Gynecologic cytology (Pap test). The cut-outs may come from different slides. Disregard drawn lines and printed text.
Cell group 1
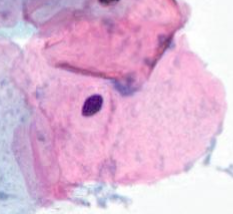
Finding: superficial squamous cell(s)
Category: normal cellular component
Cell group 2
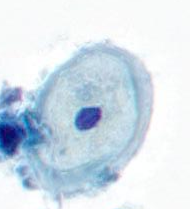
Finding: squamous cell(s) with a perinuclear halo
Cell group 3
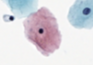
Finding: superficial squamous cell(s)
Category: normal cellular component
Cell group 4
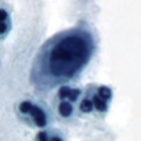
Finding: squamous metaplasia
Category: non-neoplastic finding
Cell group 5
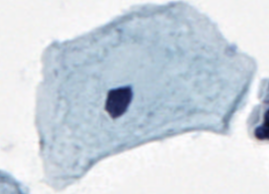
Finding: superficial squamous cell(s)
Category: normal cellular component
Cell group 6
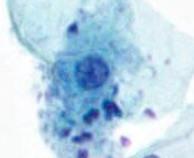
Finding: Gardnerella vaginalis
Category: organism
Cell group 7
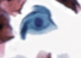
Finding: squamous metaplasia
Category: non-neoplastic finding
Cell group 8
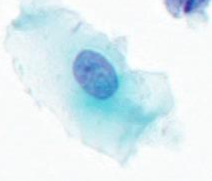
Finding: intermediate squamous cell(s)
Category: normal cellular component